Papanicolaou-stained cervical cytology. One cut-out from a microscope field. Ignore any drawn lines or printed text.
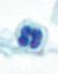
Read as polymorphonuclear neutrophil(s).